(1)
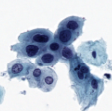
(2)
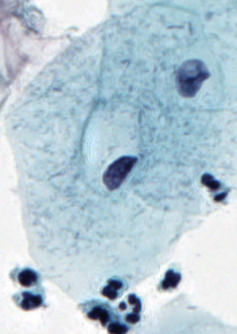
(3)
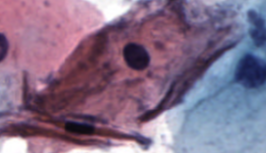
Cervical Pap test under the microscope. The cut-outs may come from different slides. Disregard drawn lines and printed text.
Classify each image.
Image 1: HSIL
Image 2: intermediate squamous cell(s)
Image 3: superficial squamous cell(s)